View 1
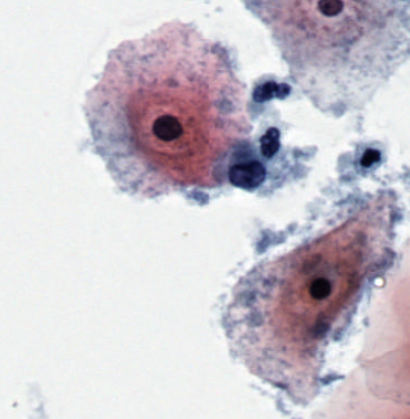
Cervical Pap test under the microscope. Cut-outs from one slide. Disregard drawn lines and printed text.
Finding: Gardnerella vaginalis
Category: organism
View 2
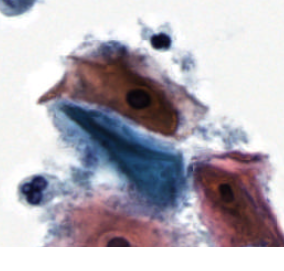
Finding: Gardnerella vaginalis
Category: organism
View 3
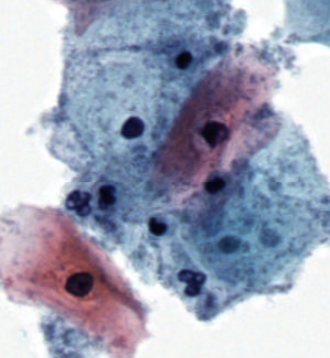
Finding: Gardnerella vaginalis
Category: organism